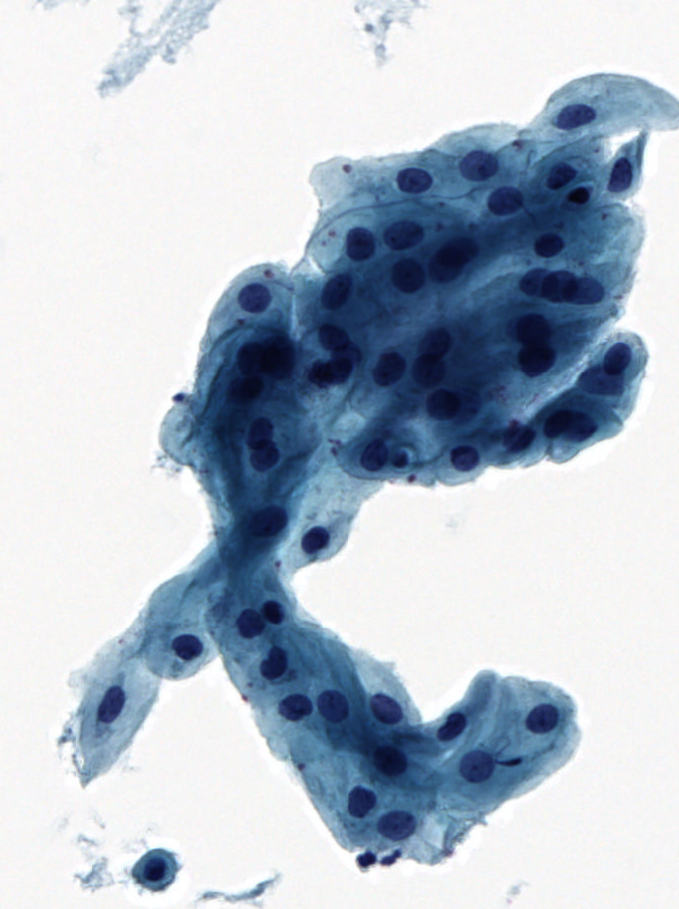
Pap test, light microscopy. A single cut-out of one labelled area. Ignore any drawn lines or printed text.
This shows parabasal cell(s).